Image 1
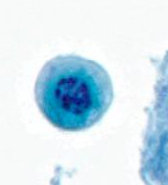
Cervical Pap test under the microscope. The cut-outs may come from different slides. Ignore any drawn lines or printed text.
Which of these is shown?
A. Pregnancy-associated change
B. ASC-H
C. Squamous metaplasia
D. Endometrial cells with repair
C. Squamous metaplasia
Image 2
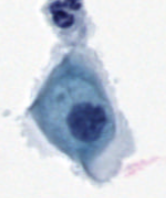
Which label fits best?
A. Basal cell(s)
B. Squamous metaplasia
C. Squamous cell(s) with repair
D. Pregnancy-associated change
C. Squamous cell(s) with repair
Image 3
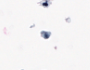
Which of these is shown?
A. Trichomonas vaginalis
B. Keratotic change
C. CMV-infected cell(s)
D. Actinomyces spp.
A. Trichomonas vaginalis